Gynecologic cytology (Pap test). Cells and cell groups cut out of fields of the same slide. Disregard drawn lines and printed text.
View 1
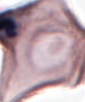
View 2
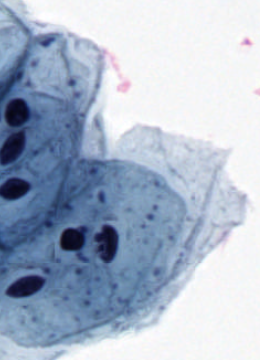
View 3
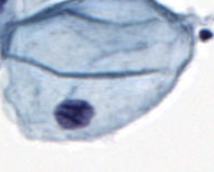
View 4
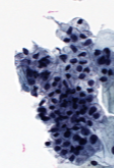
View 1: superficial squamous cell(s)
View 2: intermediate squamous cell(s)
View 3: intermediate squamous cell(s)
View 4: endocervical glandular cell(s)